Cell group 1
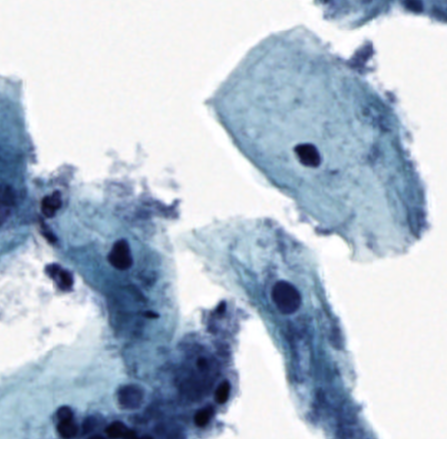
Pap test, light microscopy.
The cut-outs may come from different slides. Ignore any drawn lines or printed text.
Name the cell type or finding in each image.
Seen here: intermediate squamous cell(s) (category: normal cellular component).
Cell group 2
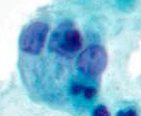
Endocervical glandular cell(s). Category: normal cellular component.
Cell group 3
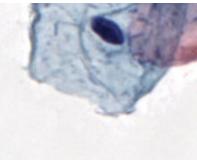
Intermediate squamous cell(s). Category: normal cellular component.
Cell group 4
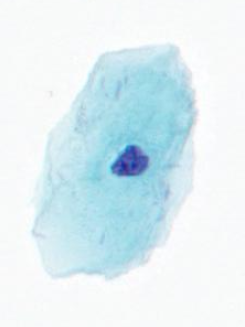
Intermediate squamous cell(s). Category: normal cellular component.